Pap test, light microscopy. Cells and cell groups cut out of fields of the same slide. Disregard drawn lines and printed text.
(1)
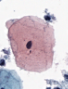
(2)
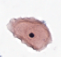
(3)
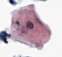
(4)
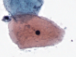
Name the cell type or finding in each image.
Image 1: superficial squamous cell(s)
Image 2: superficial squamous cell(s)
Image 3: superficial squamous cell(s)
Image 4: superficial squamous cell(s)